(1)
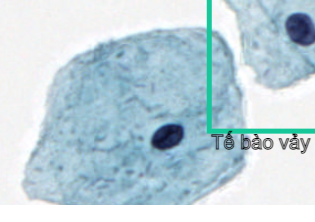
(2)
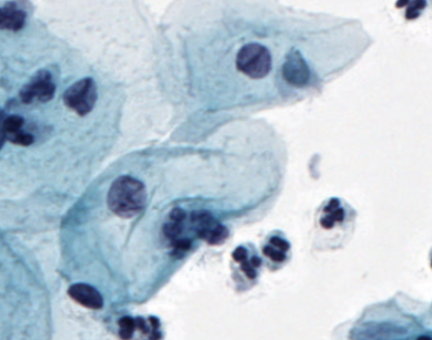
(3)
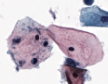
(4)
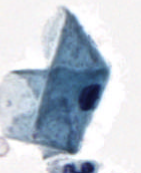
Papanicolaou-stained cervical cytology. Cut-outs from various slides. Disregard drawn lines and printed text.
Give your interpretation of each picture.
Image 1: intermediate squamous cell(s)
Image 2: intermediate squamous cell(s)
Image 3: superficial squamous cell(s)
Image 4: intermediate squamous cell(s)